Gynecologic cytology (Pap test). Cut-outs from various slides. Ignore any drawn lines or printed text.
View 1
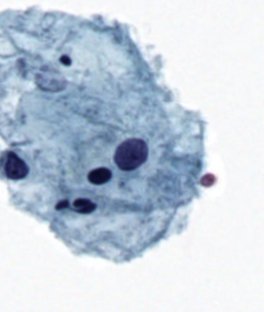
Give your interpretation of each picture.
Seen here: intermediate squamous cell(s) (category: normal cellular component).
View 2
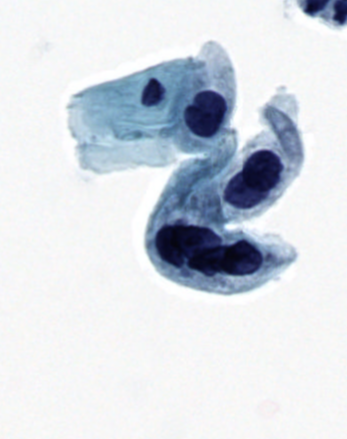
The finding here is ASC-H.
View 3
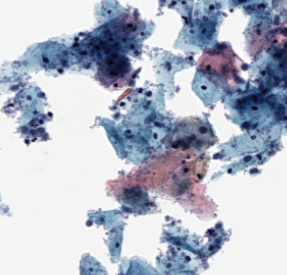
The finding here is Gardnerella vaginalis.
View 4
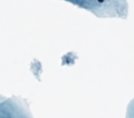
Read as Trichomonas vaginalis.